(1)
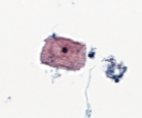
Papanicolaou-stained cervical cytology.
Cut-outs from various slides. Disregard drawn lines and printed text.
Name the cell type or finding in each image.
Interpretation: superficial squamous cell(s).
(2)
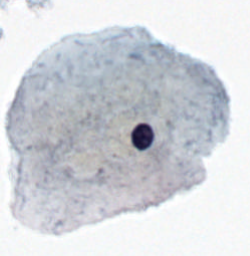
Superficial squamous cell(s). Category: normal cellular component.
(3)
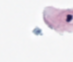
Seen here: Trichomonas vaginalis (category: organism).
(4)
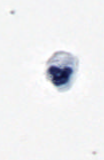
Polymorphonuclear neutrophil(s).
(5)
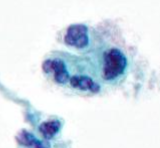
This shows polymorphonuclear neutrophil(s).
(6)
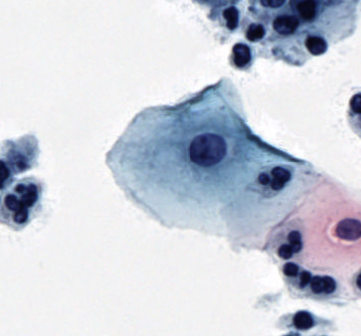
This shows intermediate squamous cell(s).